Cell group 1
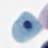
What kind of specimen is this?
Papanicolaou-stained cervical cytology.
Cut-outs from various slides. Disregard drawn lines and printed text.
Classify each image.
Interpretation: squamous metaplasia.
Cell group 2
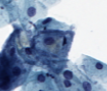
Interpretation: Candida spp.
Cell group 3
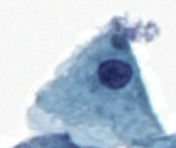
Read as intermediate squamous cell(s).
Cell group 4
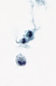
Polymorphonuclear neutrophil(s).
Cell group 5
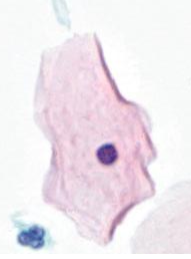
Superficial squamous cell(s).
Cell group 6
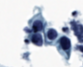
Interpretation: ASC-H.